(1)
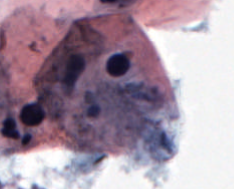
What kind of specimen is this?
Pap test, light microscopy.
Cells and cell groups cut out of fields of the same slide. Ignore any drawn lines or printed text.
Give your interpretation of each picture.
The finding here is superficial squamous cell(s).
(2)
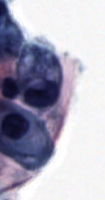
Read as endocervical glandular cell(s).